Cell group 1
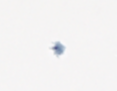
Gynecologic cytology (Pap test).
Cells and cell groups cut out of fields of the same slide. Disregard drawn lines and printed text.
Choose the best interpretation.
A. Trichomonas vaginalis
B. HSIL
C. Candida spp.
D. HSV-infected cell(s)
A. Trichomonas vaginalis
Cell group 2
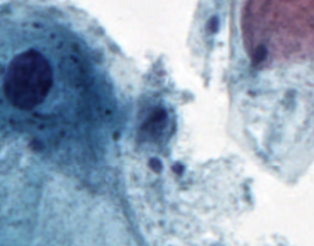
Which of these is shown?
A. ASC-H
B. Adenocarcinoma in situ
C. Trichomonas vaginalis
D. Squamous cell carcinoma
C. Trichomonas vaginalis
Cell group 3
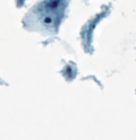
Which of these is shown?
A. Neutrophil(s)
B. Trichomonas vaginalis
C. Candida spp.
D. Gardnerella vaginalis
B. Trichomonas vaginalis